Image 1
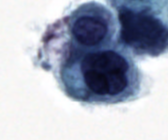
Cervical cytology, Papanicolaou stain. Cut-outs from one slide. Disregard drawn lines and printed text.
The finding here is ASC-H.
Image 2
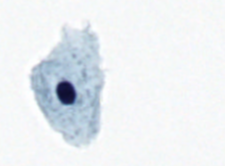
The finding here is intermediate squamous cell(s).
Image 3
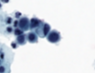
This shows ASC-H.
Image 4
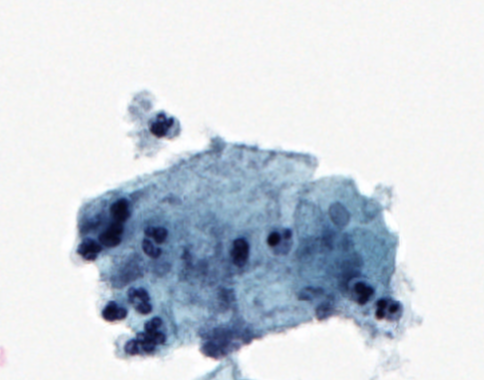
Shift in flora suggestive of bacterial vaginosis. Category: organism.
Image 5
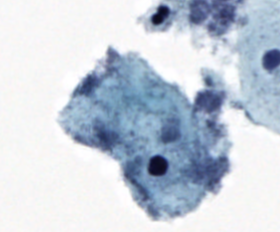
Shift in flora suggestive of bacterial vaginosis. Category: organism.
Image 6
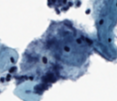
Shift in flora suggestive of bacterial vaginosis. Category: organism.